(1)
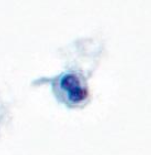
Gynecologic cytology (Pap test).
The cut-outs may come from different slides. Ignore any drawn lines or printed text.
The finding here is neutrophil(s).
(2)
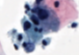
The finding here is endocervical glandular cell(s).
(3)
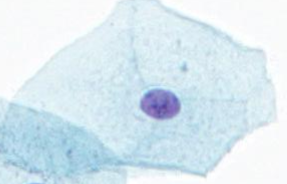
This shows intermediate squamous cell(s).
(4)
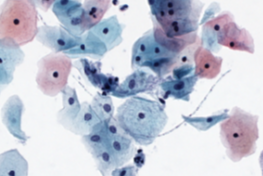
Fungal organisms morphologically consistent with Candida spp.
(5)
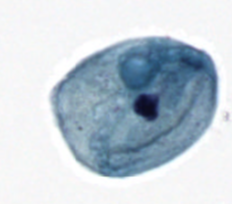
Read as superficial squamous cell(s).